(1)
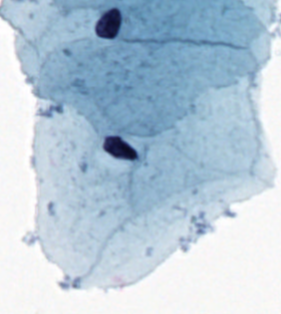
Cervical cytology, Papanicolaou stain.
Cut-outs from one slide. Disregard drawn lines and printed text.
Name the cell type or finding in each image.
Seen here: intermediate squamous cell(s) (category: normal cellular component).
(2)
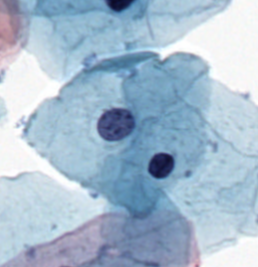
Intermediate squamous cell(s). Category: normal cellular component.
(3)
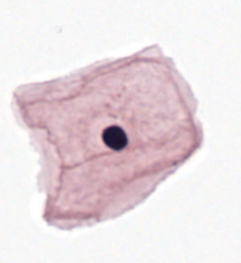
The finding here is superficial squamous cell(s).
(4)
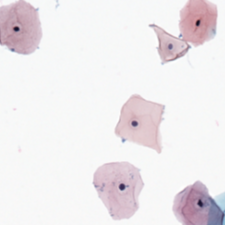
Superficial squamous cell(s).
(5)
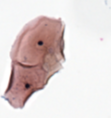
The finding here is superficial squamous cell(s).
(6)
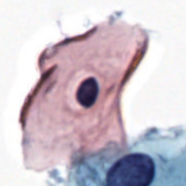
Superficial squamous cell(s). Category: normal cellular component.
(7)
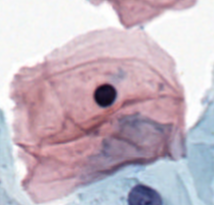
Interpretation: superficial squamous cell(s).
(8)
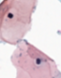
The finding here is superficial squamous cell(s).